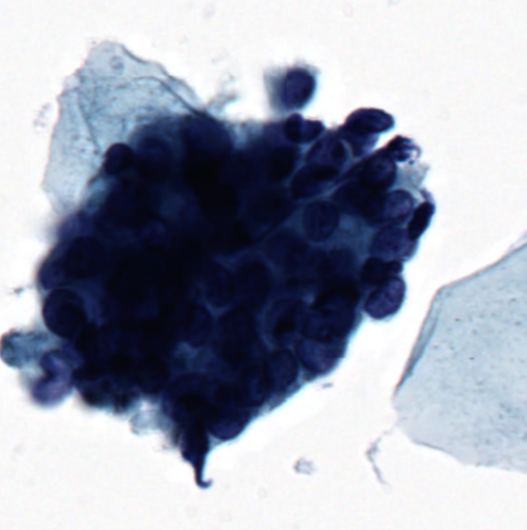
Cervical cytology, Papanicolaou stain.
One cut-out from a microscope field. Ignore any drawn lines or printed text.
Read as endocervical adenocarcinoma.